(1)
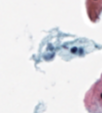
Papanicolaou-stained cervical cytology.
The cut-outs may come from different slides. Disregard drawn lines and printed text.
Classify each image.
Trichomonas vaginalis. Category: organism.
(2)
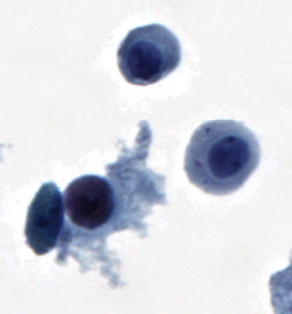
Parabasal cell(s).
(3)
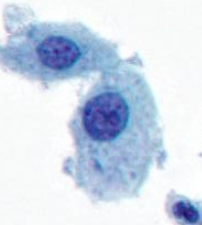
Interpretation: LSIL.
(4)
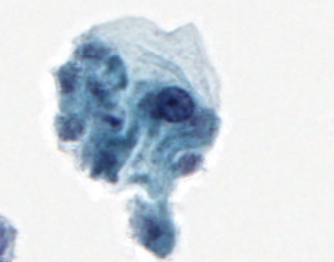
Read as intermediate squamous cell(s).